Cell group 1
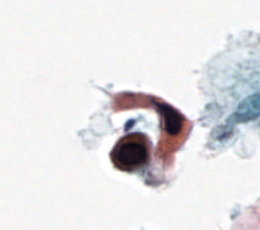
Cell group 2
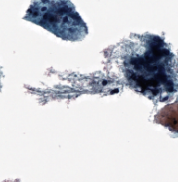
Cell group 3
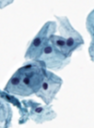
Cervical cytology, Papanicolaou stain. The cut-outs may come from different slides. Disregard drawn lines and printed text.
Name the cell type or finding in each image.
Cell group 1: squamous cell carcinoma (SCC)
Cell group 2: fungal organisms morphologically consistent with Candida spp.
Cell group 3: intermediate squamous cell(s)